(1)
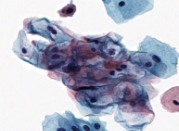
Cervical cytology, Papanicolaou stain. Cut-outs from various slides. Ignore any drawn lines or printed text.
{"finding": "LSIL", "category": "epithelial cell abnormality, squamous"}
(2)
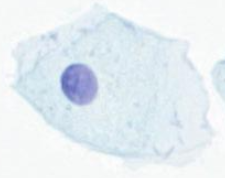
{"finding": "intermediate squamous cell(s)", "category": "normal cellular component"}
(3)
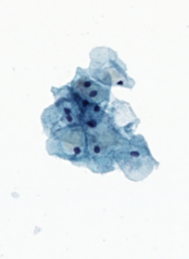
{"finding": "Gardnerella vaginalis", "category": "organism"}
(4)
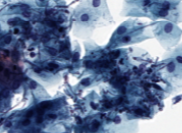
{"finding": "Candida spp.", "category": "organism"}
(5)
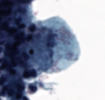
{"finding": "Gardnerella vaginalis", "category": "organism"}
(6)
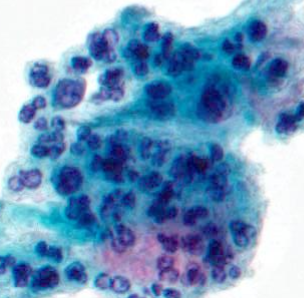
{"finding": "neutrophil(s)"}
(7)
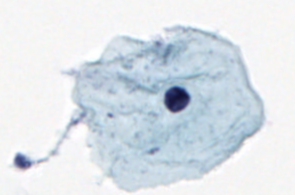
{"finding": "superficial squamous cell(s)", "category": "normal cellular component"}
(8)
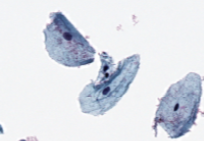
{"finding": "intermediate squamous cell(s)", "category": "normal cellular component"}